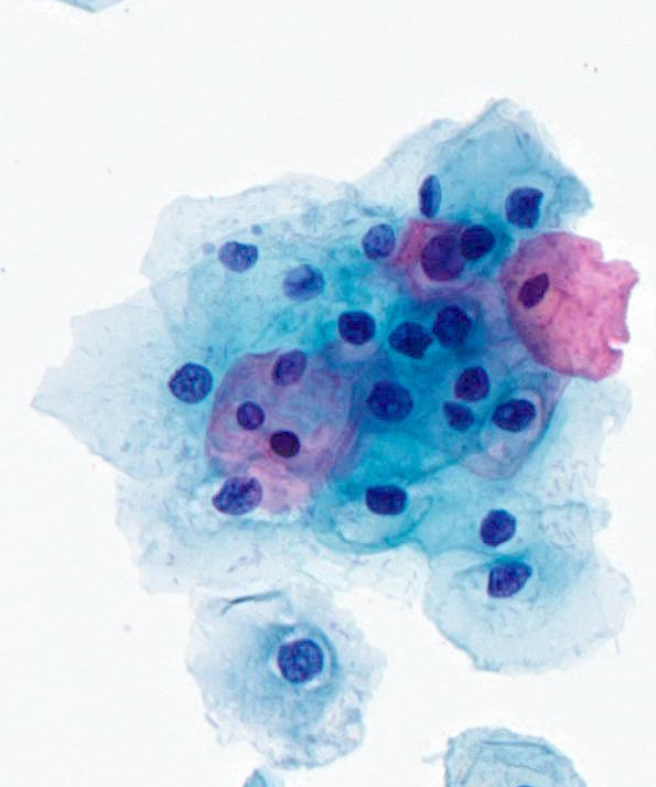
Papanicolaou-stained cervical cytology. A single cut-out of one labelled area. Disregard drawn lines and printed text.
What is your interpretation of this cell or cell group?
ASC-US.